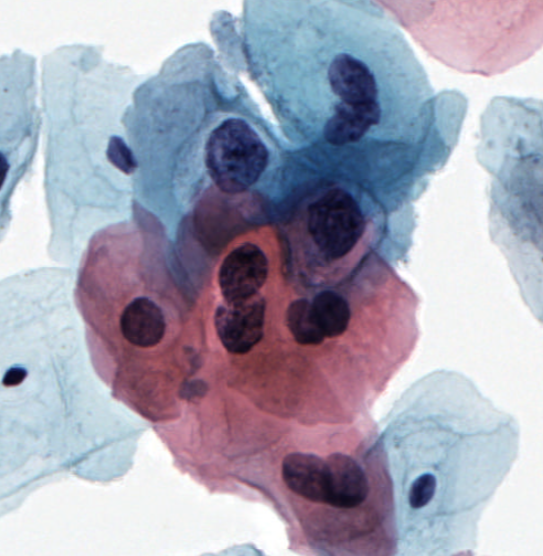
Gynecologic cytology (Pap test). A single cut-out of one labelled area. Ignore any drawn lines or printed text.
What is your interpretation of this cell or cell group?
Interpretation: LSIL.